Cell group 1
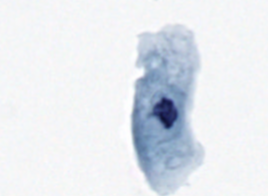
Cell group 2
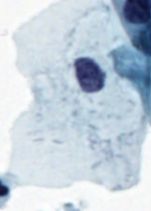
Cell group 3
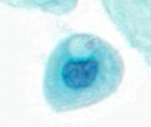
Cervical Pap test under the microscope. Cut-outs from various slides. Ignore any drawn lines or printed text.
Cell group 1: intermediate squamous cell(s)
Cell group 2: intermediate squamous cell(s)
Cell group 3: squamous metaplasia